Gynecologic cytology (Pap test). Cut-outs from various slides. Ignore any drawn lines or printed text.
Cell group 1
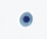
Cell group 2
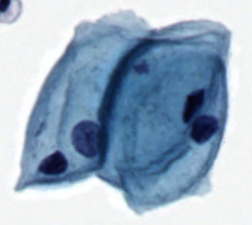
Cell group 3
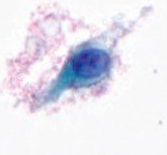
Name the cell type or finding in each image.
Cell group 1: basal cell(s)
Cell group 2: intermediate squamous cell(s)
Cell group 3: HSIL